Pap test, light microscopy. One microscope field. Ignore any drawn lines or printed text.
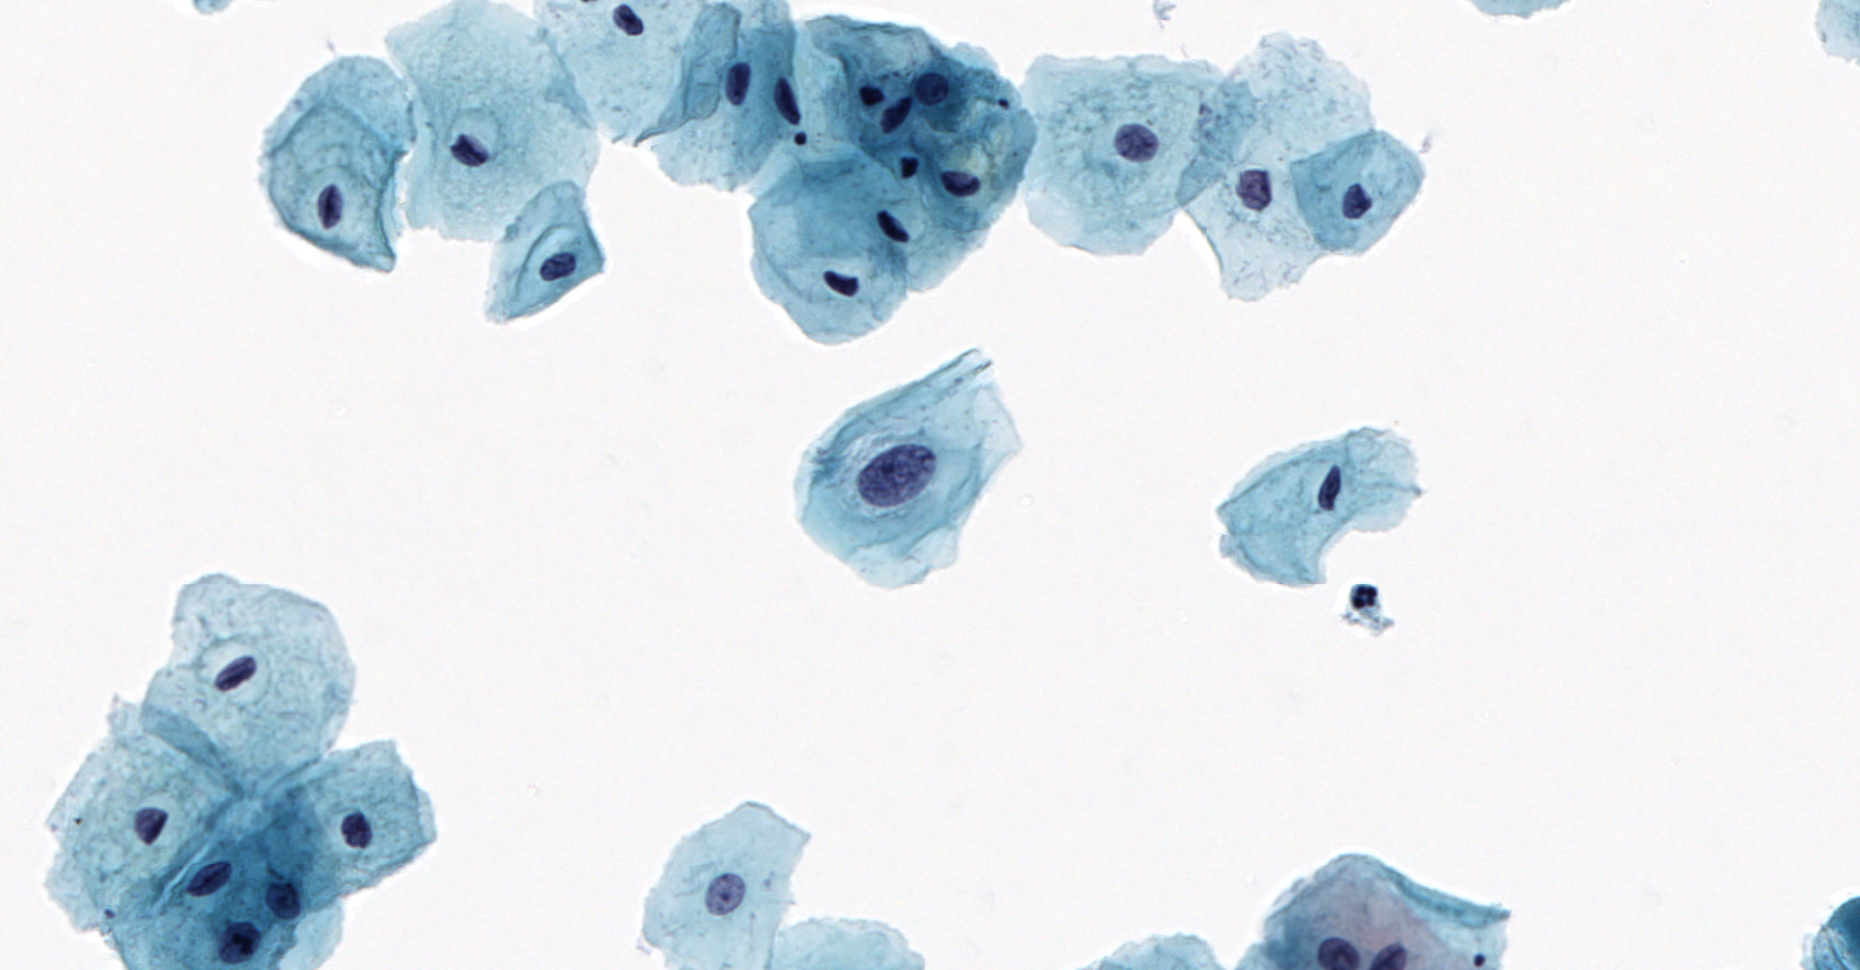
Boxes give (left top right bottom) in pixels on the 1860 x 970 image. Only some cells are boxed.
Intermediate squamous cell(s) at (11 563 481 970)
Intermediate squamous cell(s) at (190 23 621 390)
Intermediate squamous cell(s) at (568 788 824 970)
Intermediate squamous cell(s) at (638 0 857 178)
Intermediate squamous cell(s) at (1014 10 1445 311)
Intermediate squamous cell(s) at (1178 366 1475 663)